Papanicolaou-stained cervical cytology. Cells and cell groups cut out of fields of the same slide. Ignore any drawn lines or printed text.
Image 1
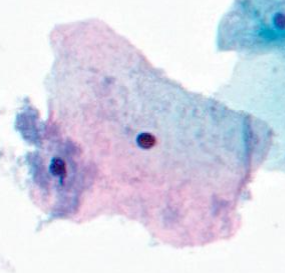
Superficial squamous cell(s).
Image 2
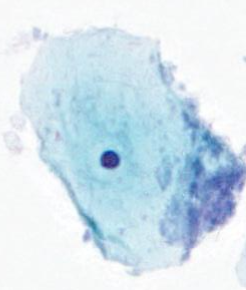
Superficial squamous cell(s).
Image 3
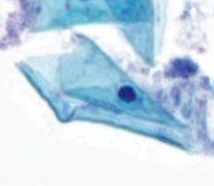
The finding here is superficial squamous cell(s).